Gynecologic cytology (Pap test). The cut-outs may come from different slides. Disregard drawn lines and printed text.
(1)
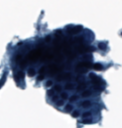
Finding: endocervical cell(s)
Category: normal cellular component
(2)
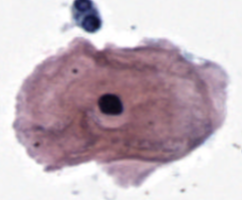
Finding: superficial squamous cell(s)
Category: normal cellular component